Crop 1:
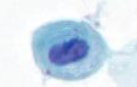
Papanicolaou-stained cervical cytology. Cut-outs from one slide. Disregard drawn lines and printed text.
Finding: squamous metaplasia
Category: non-neoplastic finding
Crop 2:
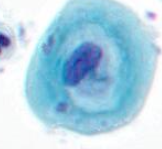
Finding: squamous metaplasia
Category: non-neoplastic finding
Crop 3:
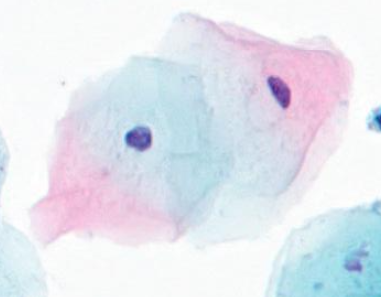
Finding: superficial squamous cell(s)
Category: normal cellular component
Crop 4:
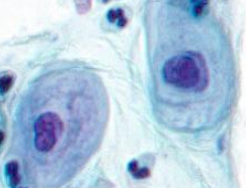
Finding: ASC-US
Category: epithelial cell abnormality, squamous